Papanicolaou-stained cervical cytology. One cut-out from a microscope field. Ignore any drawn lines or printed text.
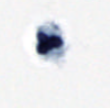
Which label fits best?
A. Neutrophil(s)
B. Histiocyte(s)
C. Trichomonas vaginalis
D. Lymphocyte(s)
A. Neutrophil(s)